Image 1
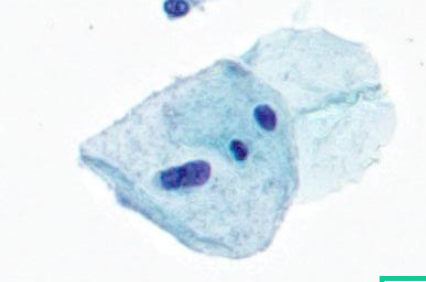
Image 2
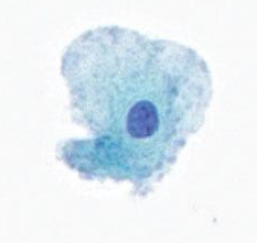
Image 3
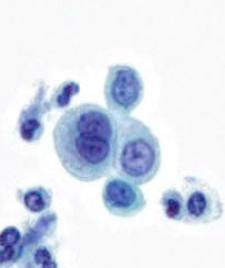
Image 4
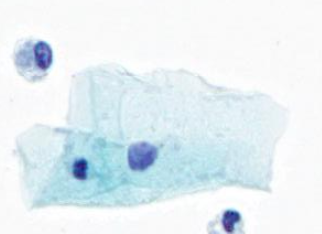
Cervical Pap test under the microscope.
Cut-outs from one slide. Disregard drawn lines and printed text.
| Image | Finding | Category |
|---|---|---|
| 1 | intermediate squamous cell(s) | normal cellular component |
| 2 | atypical squamous cells of undetermined significance (ASC-US) | epithelial cell abnormality, squamous |
| 3 | ASC-H | epithelial cell abnormality, squamous |
| 4 | atypical squamous cells of undetermined significance (ASC-US) | epithelial cell abnormality, squamous |